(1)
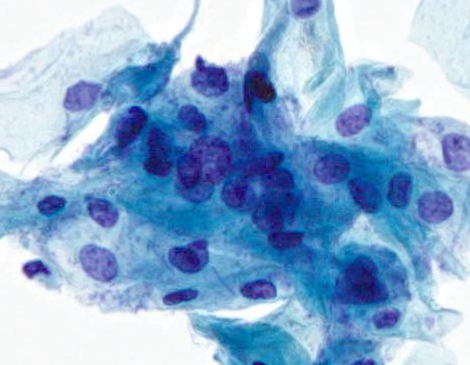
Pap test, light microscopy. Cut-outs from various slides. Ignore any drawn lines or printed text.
Finding: LSIL
Category: epithelial cell abnormality, squamous
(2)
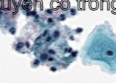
Finding: neutrophil(s)
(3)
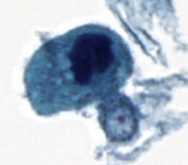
Finding: ASC-H
Category: epithelial cell abnormality, squamous